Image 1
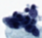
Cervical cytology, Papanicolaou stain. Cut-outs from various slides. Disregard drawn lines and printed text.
Interpretation: high-grade squamous intraepithelial lesion (HSIL).
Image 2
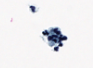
Polymorphonuclear neutrophil(s).